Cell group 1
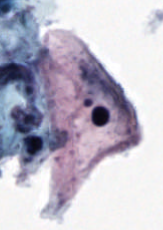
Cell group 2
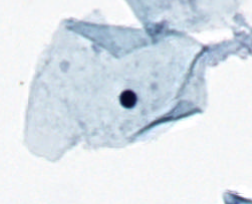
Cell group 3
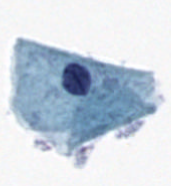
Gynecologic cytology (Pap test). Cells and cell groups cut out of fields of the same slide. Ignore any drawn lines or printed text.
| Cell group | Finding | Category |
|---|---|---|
| 1 | superficial squamous cell(s) | normal cellular component |
| 2 | superficial squamous cell(s) | normal cellular component |
| 3 | intermediate squamous cell(s) | normal cellular component |